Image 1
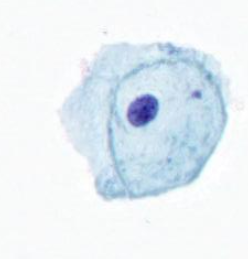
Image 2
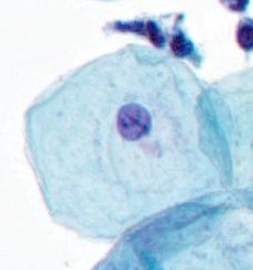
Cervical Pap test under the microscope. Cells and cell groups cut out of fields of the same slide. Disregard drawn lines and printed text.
Image 1: intermediate squamous cell(s)
Image 2: intermediate squamous cell(s)